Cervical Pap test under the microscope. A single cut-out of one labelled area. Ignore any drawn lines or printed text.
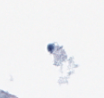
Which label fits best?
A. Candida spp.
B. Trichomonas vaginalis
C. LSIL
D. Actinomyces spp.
B. Trichomonas vaginalis